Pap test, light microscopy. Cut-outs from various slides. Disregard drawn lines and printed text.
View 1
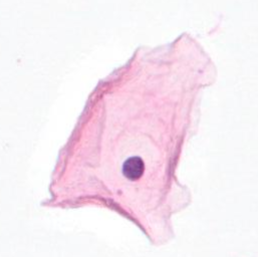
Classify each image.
Seen here: superficial squamous cell(s) (category: normal cellular component).
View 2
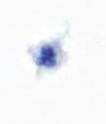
The finding here is polymorphonuclear neutrophil(s).
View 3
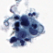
Seen here: low-grade squamous intraepithelial lesion (LSIL) (category: epithelial cell abnormality, squamous).